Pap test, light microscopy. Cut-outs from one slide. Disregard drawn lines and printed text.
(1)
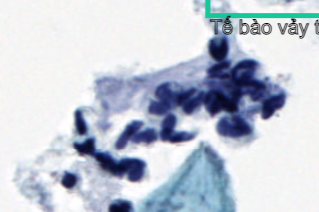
Interpretation: neutrophil(s).
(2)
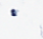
The finding here is neutrophil(s).
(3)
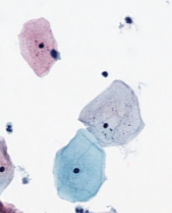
This shows superficial squamous cell(s).
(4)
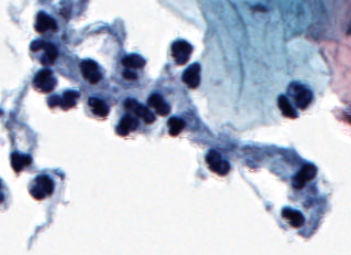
Interpretation: neutrophil(s).
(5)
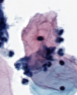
The finding here is neutrophil(s).